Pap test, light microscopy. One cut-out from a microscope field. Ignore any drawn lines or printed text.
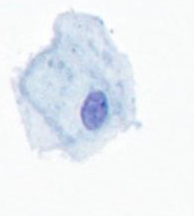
{"finding": "intermediate squamous cell(s)", "category": "normal cellular component"}